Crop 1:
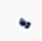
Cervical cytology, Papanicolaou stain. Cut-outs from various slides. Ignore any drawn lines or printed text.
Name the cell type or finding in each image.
This shows polymorphonuclear neutrophil(s).
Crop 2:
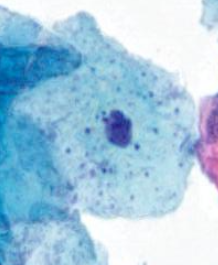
Seen here: keratotic change (category: non-neoplastic finding).
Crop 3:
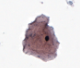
Superficial squamous cell(s). Category: normal cellular component.
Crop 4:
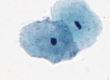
Superficial squamous cell(s).